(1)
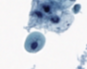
Cervical Pap test under the microscope.
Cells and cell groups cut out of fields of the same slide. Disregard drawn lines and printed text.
The finding here is squamous metaplasia.
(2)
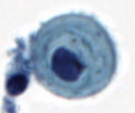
This shows squamous metaplasia.
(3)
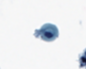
The finding here is squamous metaplasia.
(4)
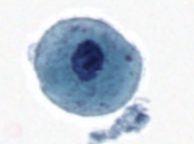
This shows squamous metaplasia.
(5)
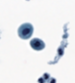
This shows squamous metaplasia.